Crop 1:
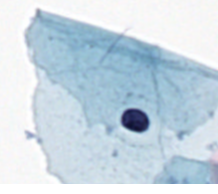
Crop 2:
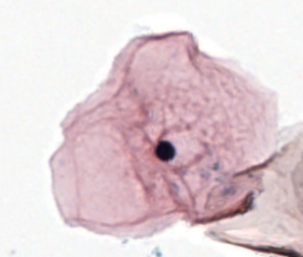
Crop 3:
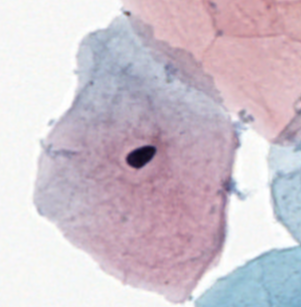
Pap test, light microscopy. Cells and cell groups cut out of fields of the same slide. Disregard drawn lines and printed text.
Crop 1: intermediate squamous cell(s)
Crop 2: superficial squamous cell(s)
Crop 3: superficial squamous cell(s)